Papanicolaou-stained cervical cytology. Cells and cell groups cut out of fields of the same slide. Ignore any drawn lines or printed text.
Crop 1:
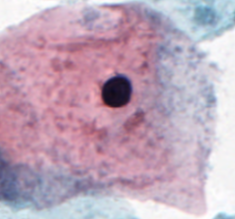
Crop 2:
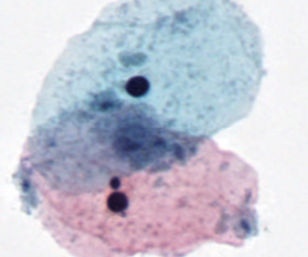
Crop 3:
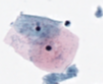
Crop 1: superficial squamous cell(s)
Crop 2: superficial squamous cell(s)
Crop 3: superficial squamous cell(s)